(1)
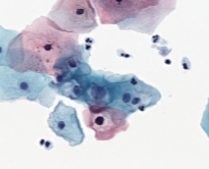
Cervical Pap test under the microscope.
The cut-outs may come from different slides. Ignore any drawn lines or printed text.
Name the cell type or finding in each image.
Seen here: LSIL (category: epithelial cell abnormality, squamous).
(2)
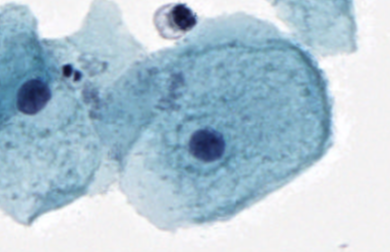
The finding here is intermediate squamous cell(s).
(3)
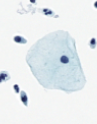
Seen here: intermediate squamous cell(s) (category: normal cellular component).
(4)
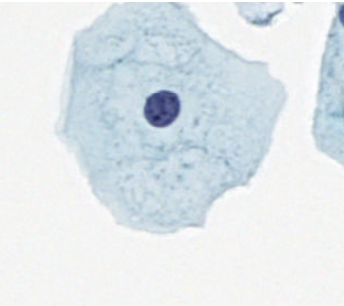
Seen here: intermediate squamous cell(s) (category: normal cellular component).